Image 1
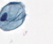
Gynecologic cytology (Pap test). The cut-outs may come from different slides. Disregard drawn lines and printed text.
Interpretation: parabasal cell(s).
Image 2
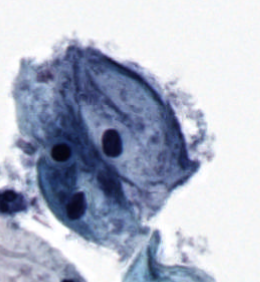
The finding here is Gardnerella vaginalis (shift in flora suggestive of bacterial vaginosis).
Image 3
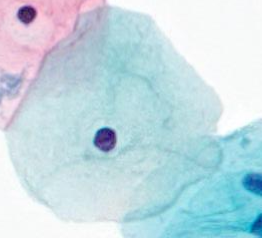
Read as superficial squamous cell(s).